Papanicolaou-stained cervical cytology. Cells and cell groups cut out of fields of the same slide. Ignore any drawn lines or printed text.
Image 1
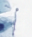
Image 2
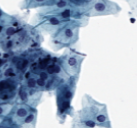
Image 1: Candida spp.
Image 2: Candida spp.